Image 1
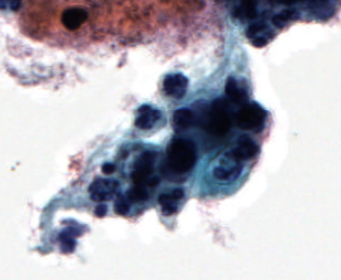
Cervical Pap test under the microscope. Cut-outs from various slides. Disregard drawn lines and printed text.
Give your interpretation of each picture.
This shows atypical squamous cells, cannot exclude HSIL (ASC-H).
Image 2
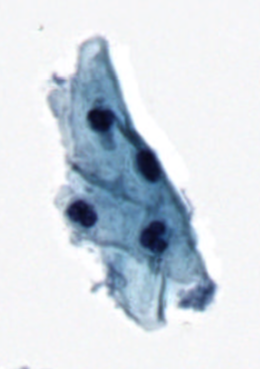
This shows superficial squamous cell(s).
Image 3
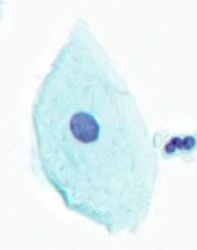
Seen here: intermediate squamous cell(s) (category: normal cellular component).
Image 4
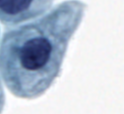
Squamous metaplasia.
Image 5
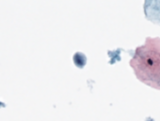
Trichomonas vaginalis.